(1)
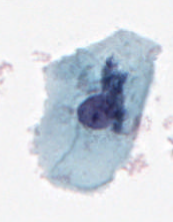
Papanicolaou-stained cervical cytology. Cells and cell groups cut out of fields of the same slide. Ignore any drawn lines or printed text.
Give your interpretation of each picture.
Read as intermediate squamous cell(s).
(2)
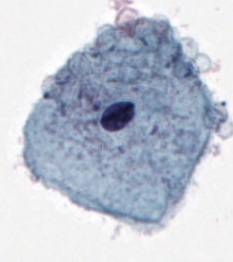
Read as intermediate squamous cell(s).
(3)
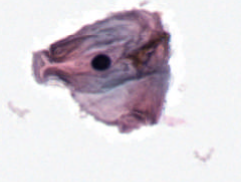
Interpretation: superficial squamous cell(s).
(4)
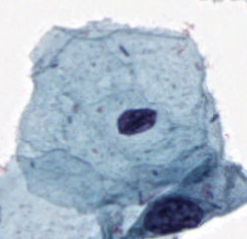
Intermediate squamous cell(s).
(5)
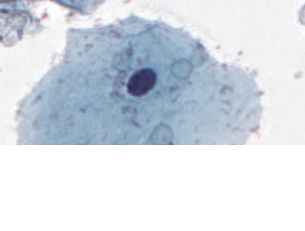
Intermediate squamous cell(s).